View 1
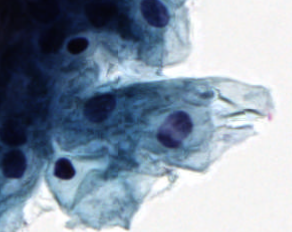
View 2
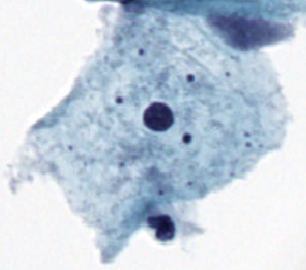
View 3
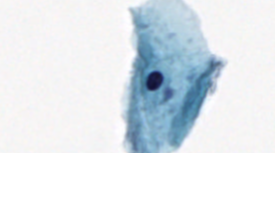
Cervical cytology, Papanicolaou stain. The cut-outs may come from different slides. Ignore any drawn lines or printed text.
View 1: intermediate squamous cell(s)
View 2: superficial squamous cell(s)
View 3: superficial squamous cell(s)